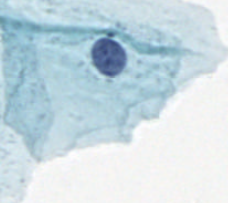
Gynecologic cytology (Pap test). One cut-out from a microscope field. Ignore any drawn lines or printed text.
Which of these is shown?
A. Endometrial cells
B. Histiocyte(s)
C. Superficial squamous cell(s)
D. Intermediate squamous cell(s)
D. Intermediate squamous cell(s)